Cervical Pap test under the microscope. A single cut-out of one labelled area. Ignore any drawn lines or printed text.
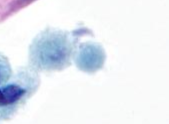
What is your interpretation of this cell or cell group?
Trichomonas vaginalis.